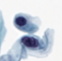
Cervical Pap test under the microscope.
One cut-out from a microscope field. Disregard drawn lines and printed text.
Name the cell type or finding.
ASC-H. Category: epithelial cell abnormality, squamous.